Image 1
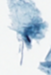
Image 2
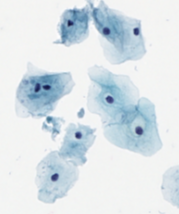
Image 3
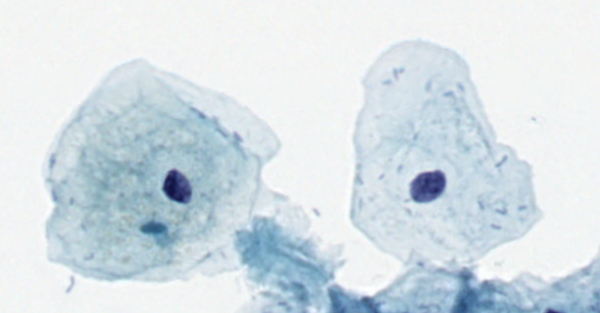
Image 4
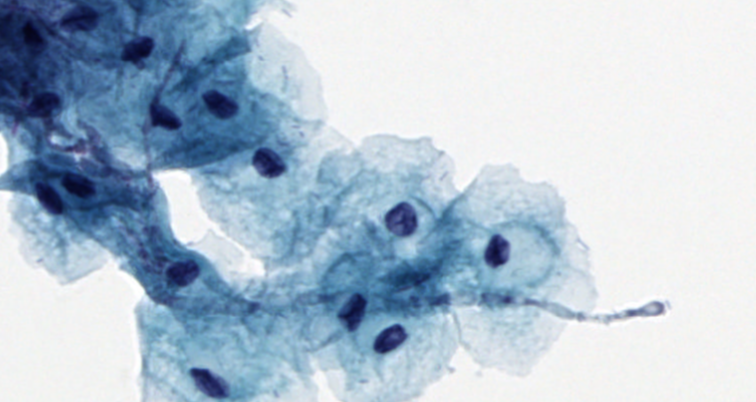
Cervical Pap test under the microscope.
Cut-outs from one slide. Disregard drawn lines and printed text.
Image 1: fungal organisms morphologically consistent with Candida spp.
Image 2: intermediate squamous cell(s)
Image 3: intermediate squamous cell(s)
Image 4: fungal organisms morphologically consistent with Candida spp.